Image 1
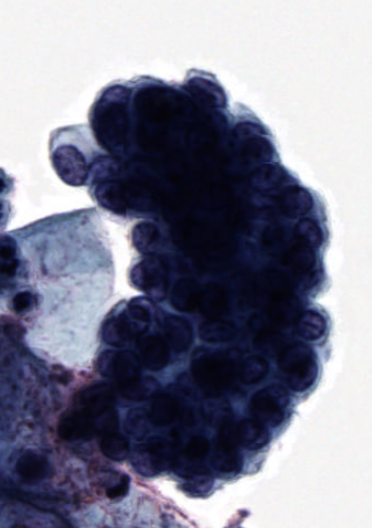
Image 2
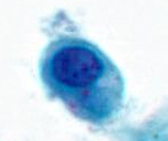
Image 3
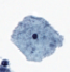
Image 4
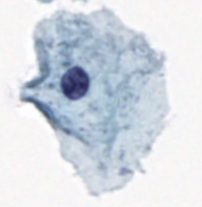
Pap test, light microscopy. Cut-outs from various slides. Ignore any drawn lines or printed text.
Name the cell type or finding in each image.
Image 1: endometrial cells
Image 2: squamous metaplasia
Image 3: Gardnerella vaginalis (shift in flora suggestive of bacterial vaginosis)
Image 4: intermediate squamous cell(s)